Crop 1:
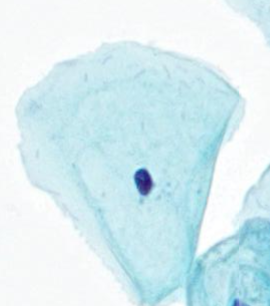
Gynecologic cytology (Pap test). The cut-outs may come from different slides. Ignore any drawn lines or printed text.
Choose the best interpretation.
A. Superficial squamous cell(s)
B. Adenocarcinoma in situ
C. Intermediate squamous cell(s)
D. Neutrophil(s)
A. Superficial squamous cell(s)
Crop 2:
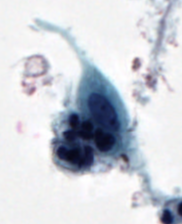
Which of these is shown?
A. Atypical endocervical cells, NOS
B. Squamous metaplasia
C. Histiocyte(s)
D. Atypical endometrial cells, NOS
B. Squamous metaplasia